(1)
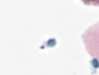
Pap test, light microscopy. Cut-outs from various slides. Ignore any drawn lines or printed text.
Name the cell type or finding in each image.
The finding here is Trichomonas vaginalis.
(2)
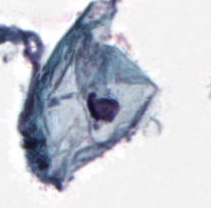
The finding here is intermediate squamous cell(s).
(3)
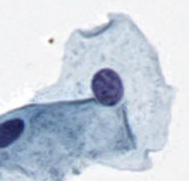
Read as intermediate squamous cell(s).
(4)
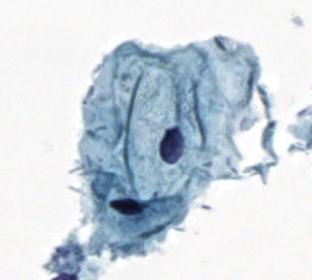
The finding here is superficial squamous cell(s).